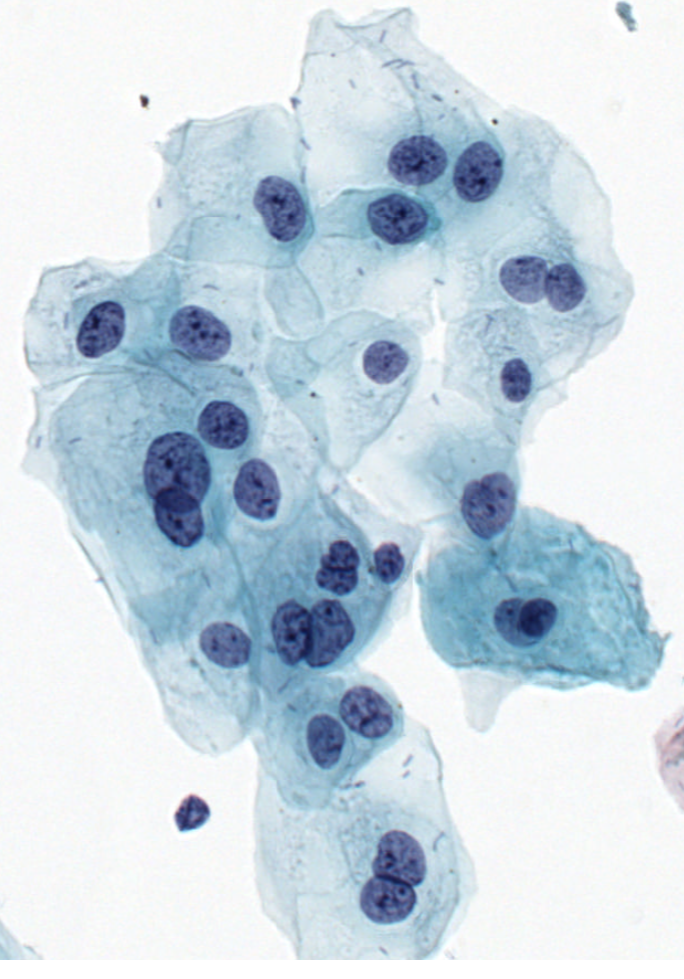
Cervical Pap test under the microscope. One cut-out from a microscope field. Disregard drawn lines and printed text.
Finding: LSIL
Category: epithelial cell abnormality, squamous